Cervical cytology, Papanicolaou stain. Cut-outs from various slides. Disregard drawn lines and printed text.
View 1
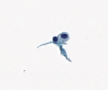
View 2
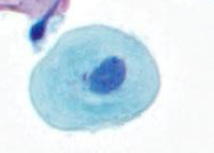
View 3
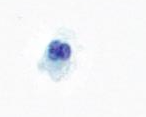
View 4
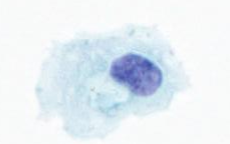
View 1: polymorphonuclear neutrophil(s)
View 2: intermediate squamous cell(s)
View 3: polymorphonuclear neutrophil(s)
View 4: low-grade squamous intraepithelial lesion (LSIL)